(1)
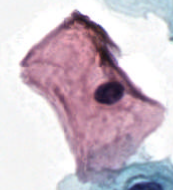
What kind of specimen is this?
Papanicolaou-stained cervical cytology.
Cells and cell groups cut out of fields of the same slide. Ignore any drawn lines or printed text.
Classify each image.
The finding here is superficial squamous cell(s).
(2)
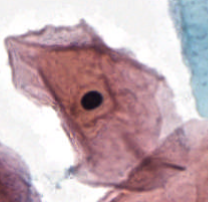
Superficial squamous cell(s). Category: normal cellular component.
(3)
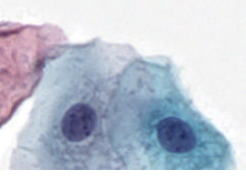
This shows intermediate squamous cell(s).
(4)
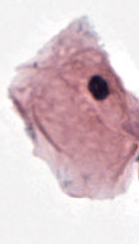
The finding here is superficial squamous cell(s).